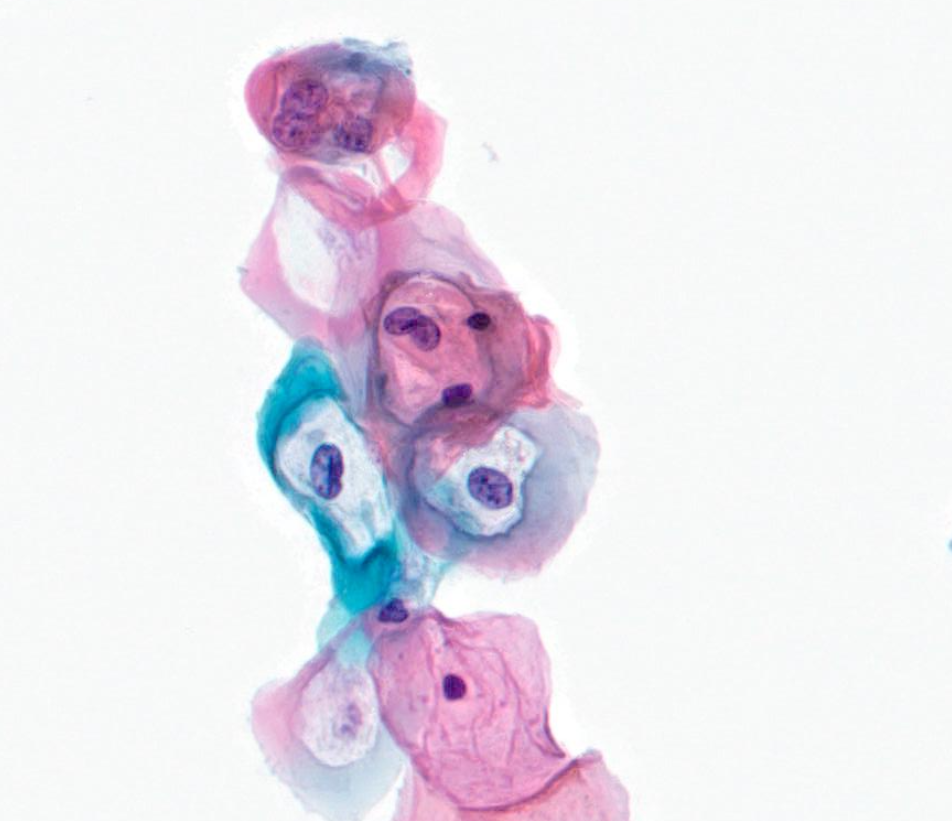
Pap test, light microscopy.
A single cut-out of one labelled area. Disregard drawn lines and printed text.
Seen here: LSIL (category: epithelial cell abnormality, squamous).